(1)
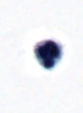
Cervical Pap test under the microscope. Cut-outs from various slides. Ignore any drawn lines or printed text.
Interpretation: polymorphonuclear neutrophil(s).
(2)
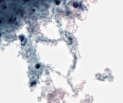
Seen here: Candida spp. (category: organism).
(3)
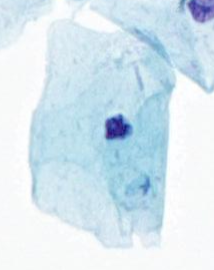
Read as atypical squamous cells of undetermined significance (ASC-US).
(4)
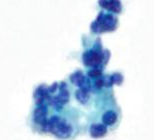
The finding here is polymorphonuclear neutrophil(s).
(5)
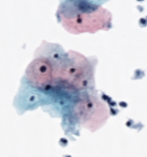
Interpretation: superficial squamous cell(s).
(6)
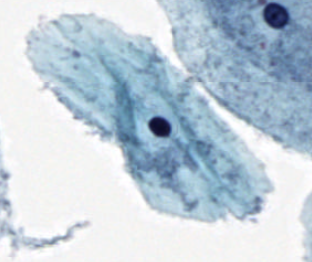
The finding here is Gardnerella vaginalis.
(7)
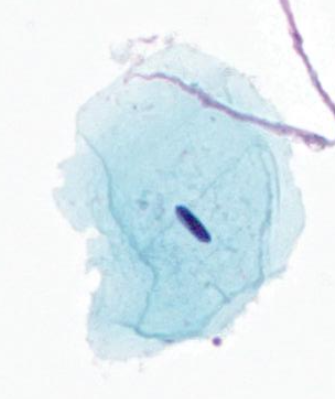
Read as superficial squamous cell(s).
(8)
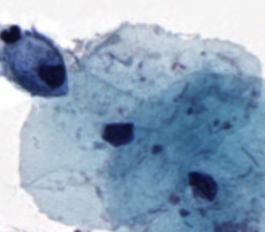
The finding here is intermediate squamous cell(s).